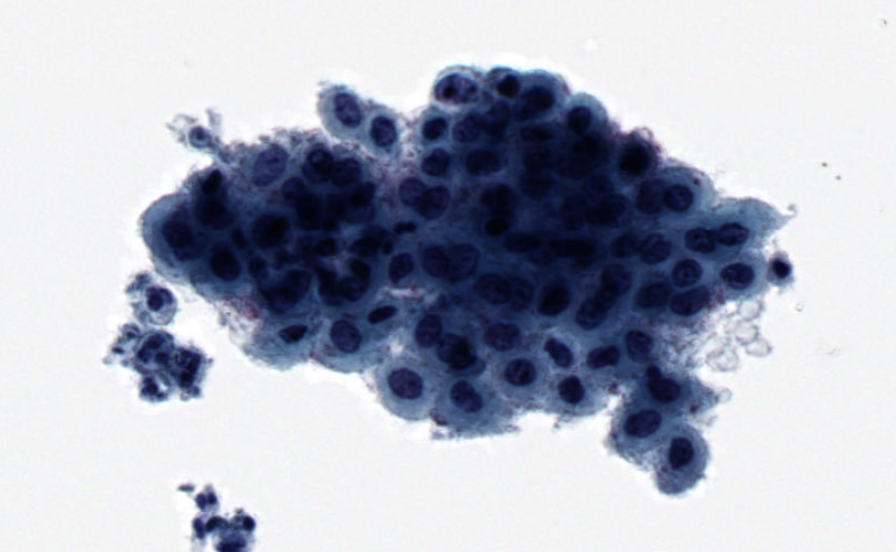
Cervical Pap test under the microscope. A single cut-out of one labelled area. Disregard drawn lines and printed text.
Seen here: parabasal cell(s) (category: normal cellular component).